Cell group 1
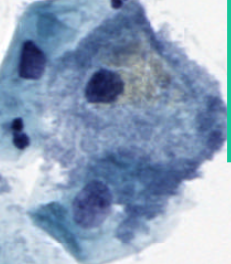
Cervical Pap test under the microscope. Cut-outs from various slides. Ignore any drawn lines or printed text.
This shows Gardnerella vaginalis (shift in flora suggestive of bacterial vaginosis).
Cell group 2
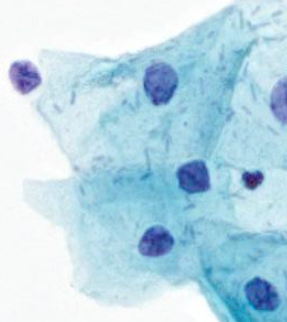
Superficial squamous cell(s). Category: normal cellular component.
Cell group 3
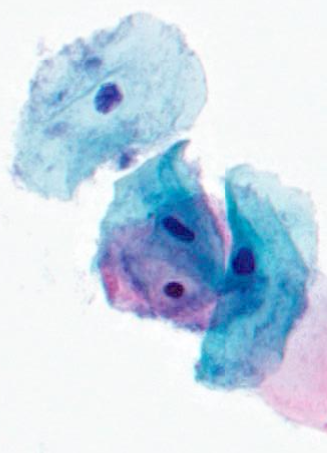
The finding here is intermediate squamous cell(s).
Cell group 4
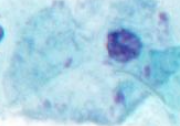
Gardnerella vaginalis (shift in flora suggestive of bacterial vaginosis).
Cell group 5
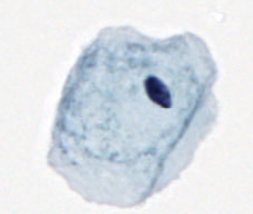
Read as intermediate squamous cell(s).